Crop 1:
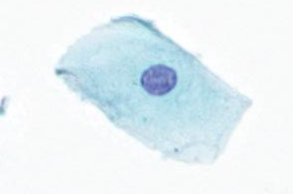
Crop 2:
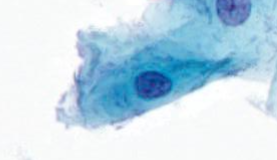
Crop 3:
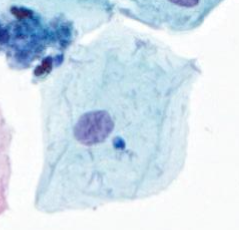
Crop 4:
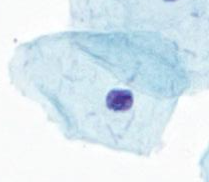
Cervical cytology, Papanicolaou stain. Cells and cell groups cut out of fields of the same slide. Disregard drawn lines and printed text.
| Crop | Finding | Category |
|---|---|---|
| 1 | intermediate squamous cell(s) | normal cellular component |
| 2 | intermediate squamous cell(s) | normal cellular component |
| 3 | intermediate squamous cell(s) | normal cellular component |
| 4 | intermediate squamous cell(s) | normal cellular component |